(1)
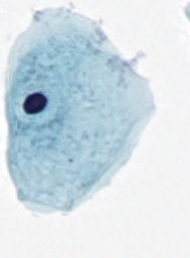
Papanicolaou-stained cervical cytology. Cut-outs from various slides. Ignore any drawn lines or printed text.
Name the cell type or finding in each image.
Seen here: superficial squamous cell(s) (category: normal cellular component).
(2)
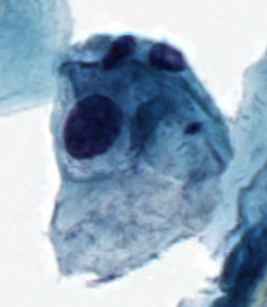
This shows LSIL.
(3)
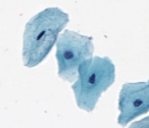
The finding here is intermediate squamous cell(s).
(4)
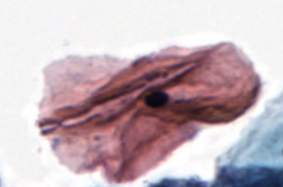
The finding here is superficial squamous cell(s).
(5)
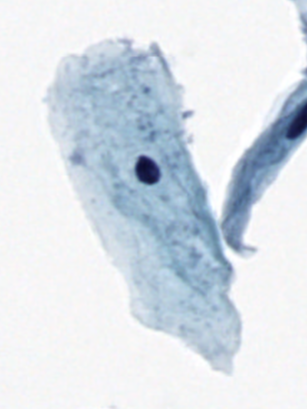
Superficial squamous cell(s). Category: normal cellular component.
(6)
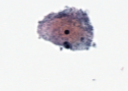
Read as superficial squamous cell(s).